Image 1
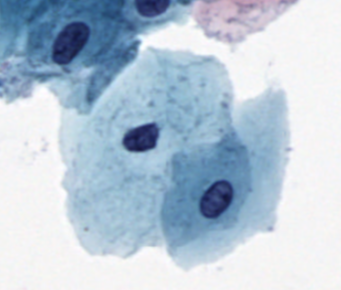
Cervical cytology, Papanicolaou stain.
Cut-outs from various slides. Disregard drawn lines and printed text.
Finding: intermediate squamous cell(s)
Category: normal cellular component
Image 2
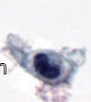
Finding: polymorphonuclear neutrophil(s)
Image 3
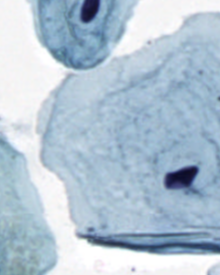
Finding: superficial squamous cell(s)
Category: normal cellular component
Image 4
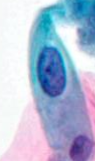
Finding: squamous metaplasia
Category: non-neoplastic finding
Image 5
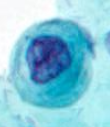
Finding: HSIL
Category: epithelial cell abnormality, squamous
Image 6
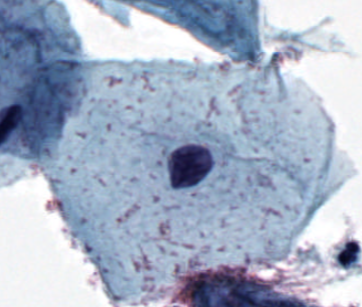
Finding: intermediate squamous cell(s)
Category: normal cellular component
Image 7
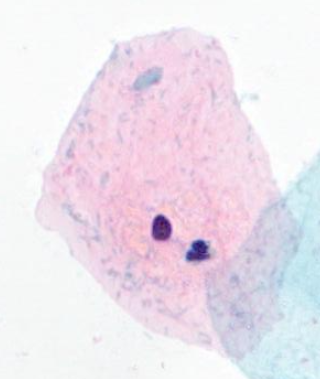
Finding: superficial squamous cell(s)
Category: normal cellular component
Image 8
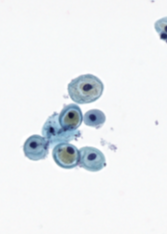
Finding: parabasal cell(s)
Category: normal cellular component